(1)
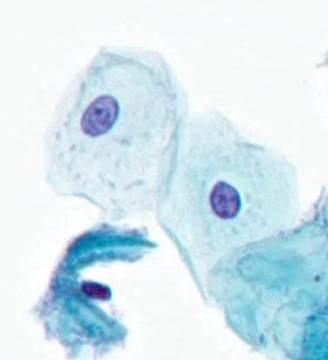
Cervical cytology, Papanicolaou stain.
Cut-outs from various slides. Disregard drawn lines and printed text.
Seen here: superficial squamous cell(s) (category: normal cellular component).
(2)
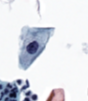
LSIL. Category: epithelial cell abnormality, squamous.
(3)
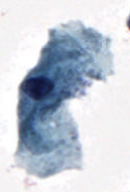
Seen here: intermediate squamous cell(s) (category: normal cellular component).
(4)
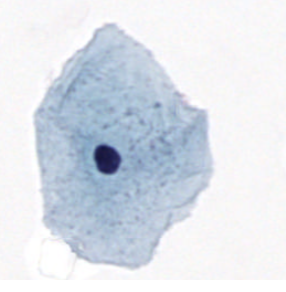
The finding here is superficial squamous cell(s).
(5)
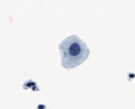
The finding here is squamous metaplasia.
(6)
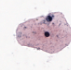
Interpretation: superficial squamous cell(s).